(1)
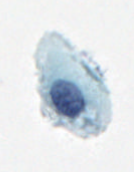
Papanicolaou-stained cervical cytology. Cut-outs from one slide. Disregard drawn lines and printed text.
Intermediate squamous cell(s).
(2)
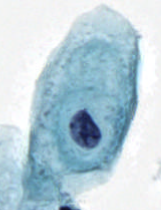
Intermediate squamous cell(s). Category: normal cellular component.
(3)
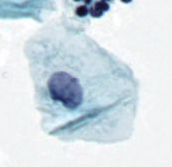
Read as intermediate squamous cell(s).
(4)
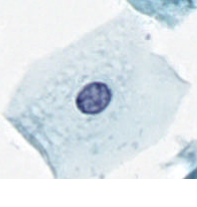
The finding here is intermediate squamous cell(s).
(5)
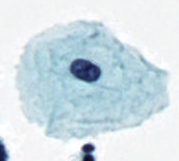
Intermediate squamous cell(s). Category: normal cellular component.
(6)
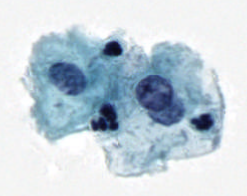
Read as intermediate squamous cell(s).